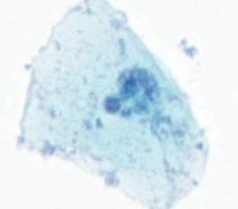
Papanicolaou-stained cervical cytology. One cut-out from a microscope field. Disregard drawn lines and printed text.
Gardnerella vaginalis (shift in flora suggestive of bacterial vaginosis).